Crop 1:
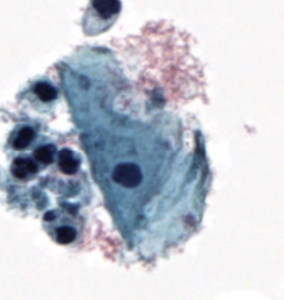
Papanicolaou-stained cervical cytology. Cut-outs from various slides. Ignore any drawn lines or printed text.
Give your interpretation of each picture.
Interpretation: intermediate squamous cell(s).
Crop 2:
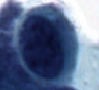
The finding here is HSIL.
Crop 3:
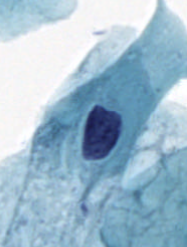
Read as intermediate squamous cell(s).
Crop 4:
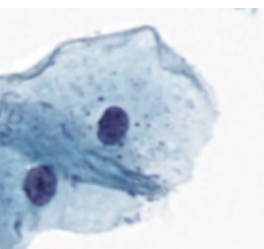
Interpretation: intermediate squamous cell(s).